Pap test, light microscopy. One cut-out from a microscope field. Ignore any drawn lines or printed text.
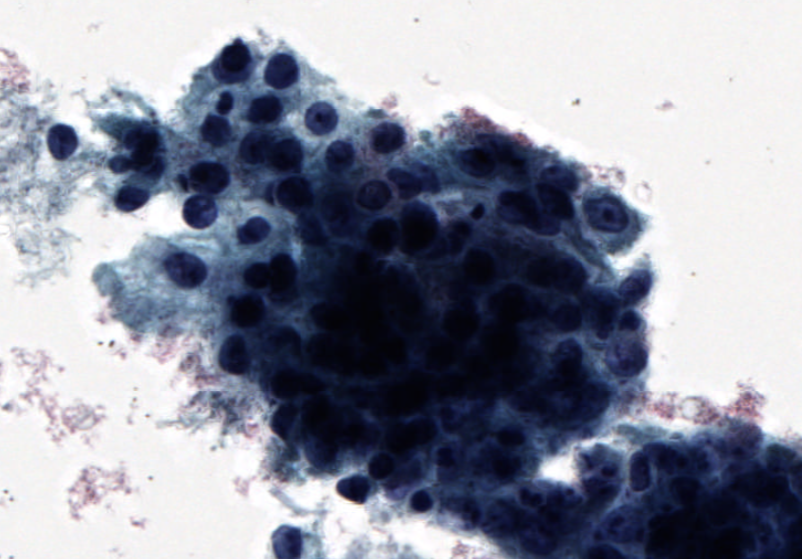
Finding: adenocarcinoma, NOS
Category: epithelial cell abnormality, glandular